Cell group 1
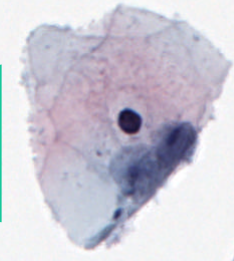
Gynecologic cytology (Pap test).
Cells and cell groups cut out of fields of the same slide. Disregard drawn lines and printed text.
Read as superficial squamous cell(s).
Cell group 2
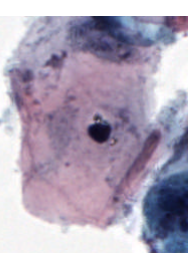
This shows superficial squamous cell(s).
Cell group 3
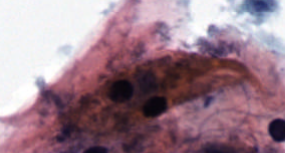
Interpretation: superficial squamous cell(s).
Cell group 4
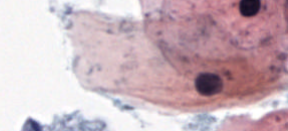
Superficial squamous cell(s).
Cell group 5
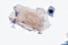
Keratotic change. Category: non-neoplastic finding.
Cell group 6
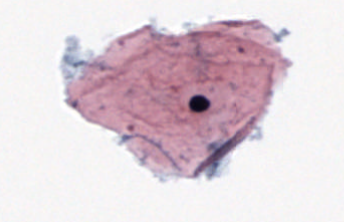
This shows superficial squamous cell(s).
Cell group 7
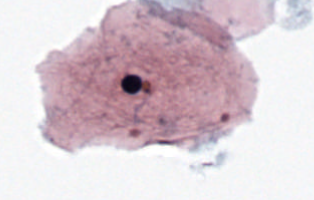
The finding here is superficial squamous cell(s).
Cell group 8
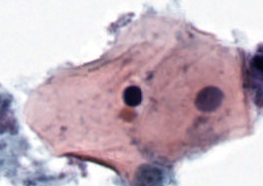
The finding here is superficial squamous cell(s).